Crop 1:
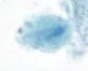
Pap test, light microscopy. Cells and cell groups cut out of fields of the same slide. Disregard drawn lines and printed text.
Trichomonas vaginalis. Category: organism.
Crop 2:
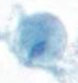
This shows Trichomonas vaginalis.
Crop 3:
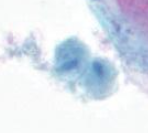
Read as Trichomonas vaginalis.
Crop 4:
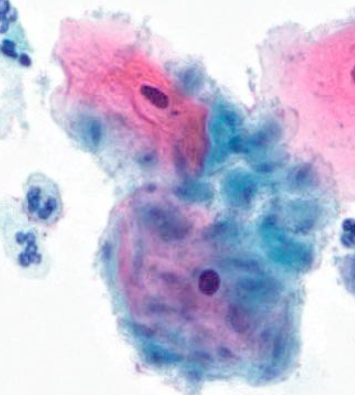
Interpretation: Trichomonas vaginalis.
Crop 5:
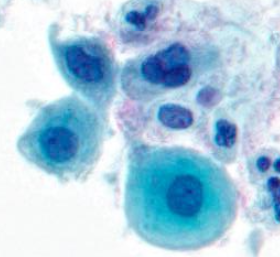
Seen here: squamous metaplasia (category: non-neoplastic finding).
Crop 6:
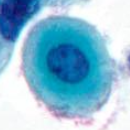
Read as parabasal cell(s).
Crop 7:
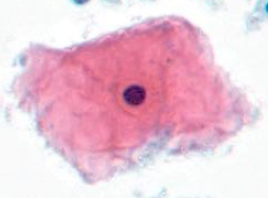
This shows superficial squamous cell(s).
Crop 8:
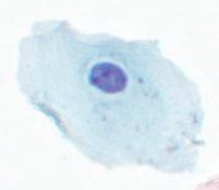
Read as intermediate squamous cell(s).